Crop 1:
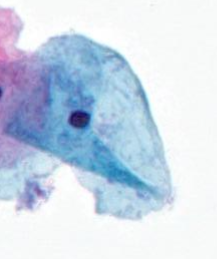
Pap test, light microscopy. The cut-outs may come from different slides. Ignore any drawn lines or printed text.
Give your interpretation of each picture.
Seen here: superficial squamous cell(s) (category: normal cellular component).
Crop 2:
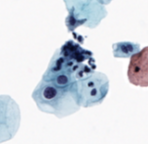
Low-grade squamous intraepithelial lesion (LSIL). Category: epithelial cell abnormality, squamous.
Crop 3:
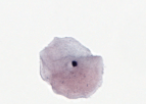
Superficial squamous cell(s). Category: normal cellular component.
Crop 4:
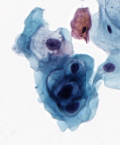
Read as low-grade squamous intraepithelial lesion (LSIL).
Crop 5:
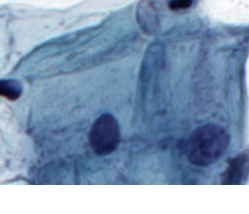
Read as intermediate squamous cell(s).